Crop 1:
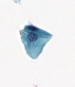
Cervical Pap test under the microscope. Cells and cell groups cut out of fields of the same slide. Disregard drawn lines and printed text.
{"finding": "squamous metaplasia", "category": "non-neoplastic finding"}
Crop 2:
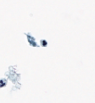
{"finding": "neutrophil(s)"}
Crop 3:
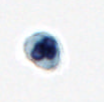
{"finding": "neutrophil(s)"}
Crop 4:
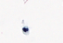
{"finding": "neutrophil(s)"}
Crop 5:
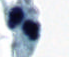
{"finding": "neutrophil(s)"}